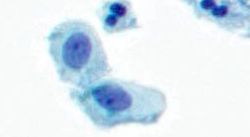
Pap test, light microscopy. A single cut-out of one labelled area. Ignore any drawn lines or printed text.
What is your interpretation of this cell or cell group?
Interpretation: parabasal cell(s).